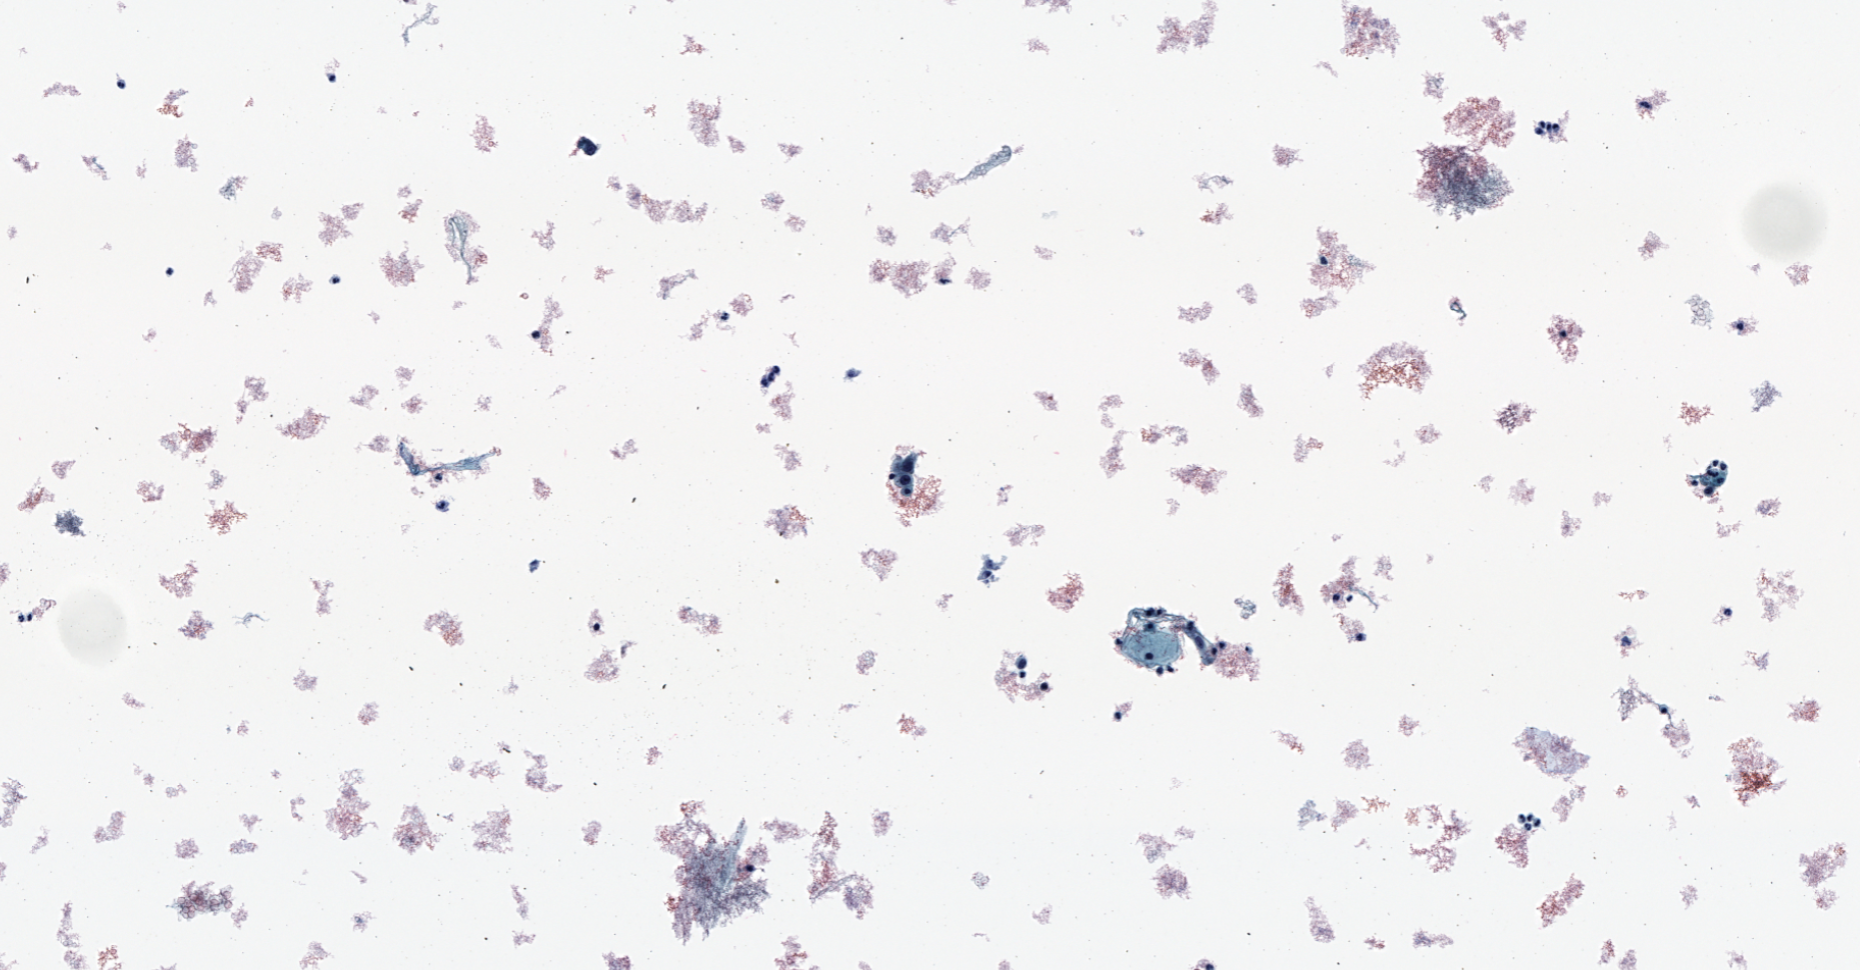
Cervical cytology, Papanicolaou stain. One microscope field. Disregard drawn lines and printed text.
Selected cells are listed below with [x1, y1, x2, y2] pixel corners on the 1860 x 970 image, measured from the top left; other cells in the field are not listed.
Lymphocyte(s) at [1021, 664, 1070, 713]